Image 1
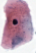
Papanicolaou-stained cervical cytology.
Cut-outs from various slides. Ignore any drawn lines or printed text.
This shows superficial squamous cell(s).
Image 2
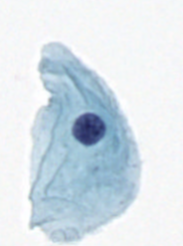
This shows intermediate squamous cell(s).
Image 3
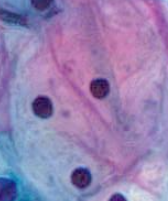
Read as superficial squamous cell(s).
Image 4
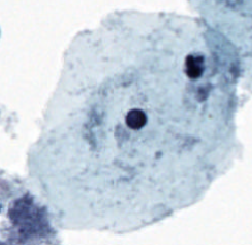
Intermediate squamous cell(s).
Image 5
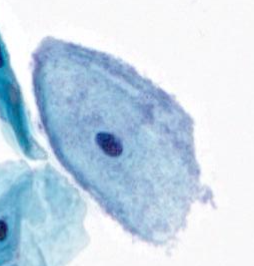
The finding here is shift in flora suggestive of bacterial vaginosis.